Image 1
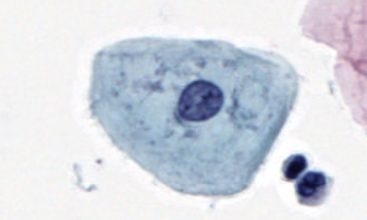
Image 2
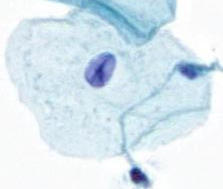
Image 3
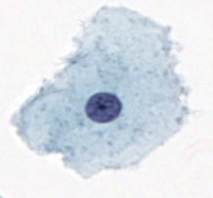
Gynecologic cytology (Pap test).
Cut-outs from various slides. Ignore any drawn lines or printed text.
Image 1: intermediate squamous cell(s)
Image 2: intermediate squamous cell(s)
Image 3: intermediate squamous cell(s)